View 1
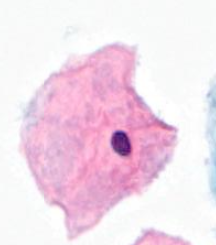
Cervical cytology, Papanicolaou stain.
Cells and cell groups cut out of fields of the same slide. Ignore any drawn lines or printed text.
{"finding": "superficial squamous cell(s)", "category": "normal cellular component"}
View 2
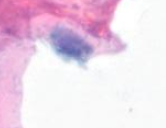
{"finding": "Trichomonas vaginalis", "category": "organism"}
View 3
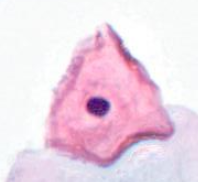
{"finding": "superficial squamous cell(s)", "category": "normal cellular component"}